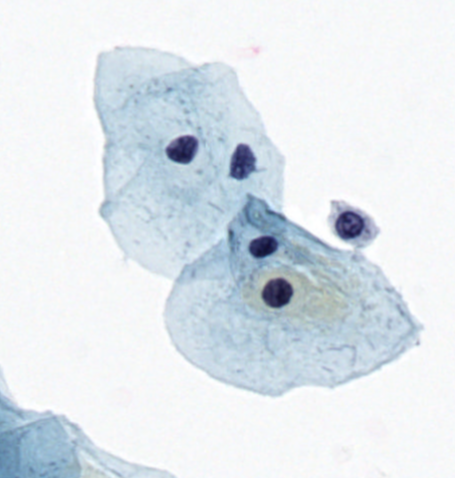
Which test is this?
Cervical cytology, Papanicolaou stain.
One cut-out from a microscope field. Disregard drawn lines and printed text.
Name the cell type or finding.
Read as intermediate squamous cell(s).